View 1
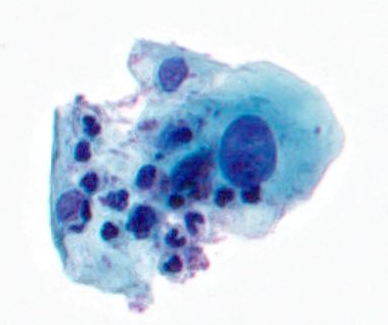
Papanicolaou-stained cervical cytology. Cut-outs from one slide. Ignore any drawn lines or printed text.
{"finding": "LSIL", "category": "epithelial cell abnormality, squamous"}
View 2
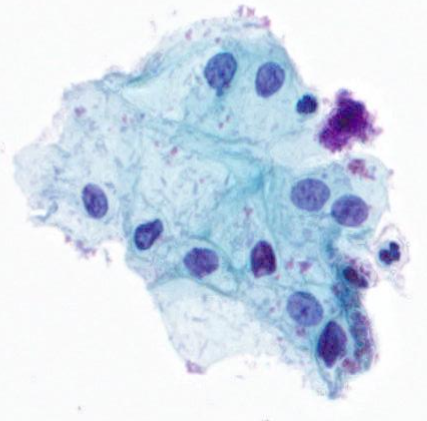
{"finding": "intermediate squamous cell(s)", "category": "normal cellular component"}
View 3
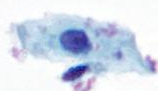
{"finding": "intermediate squamous cell(s)", "category": "normal cellular component"}
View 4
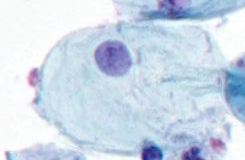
{"finding": "intermediate squamous cell(s)", "category": "normal cellular component"}
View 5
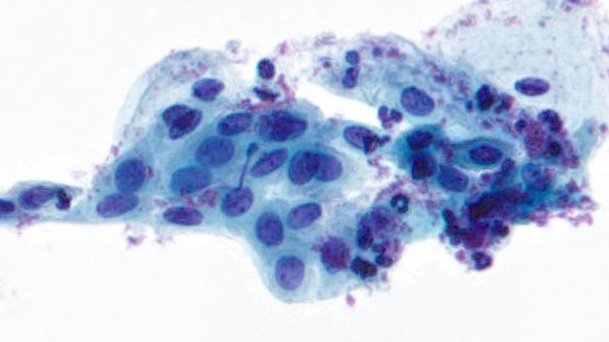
{"finding": "parabasal cell(s)", "category": "normal cellular component"}
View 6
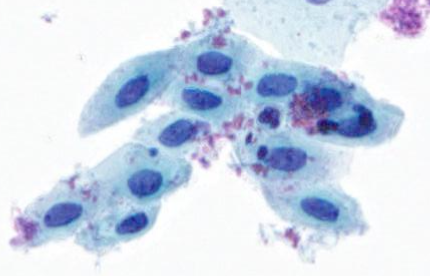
{"finding": "parabasal cell(s)", "category": "normal cellular component"}
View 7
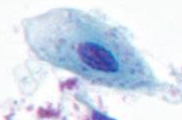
{"finding": "ASC-US", "category": "epithelial cell abnormality, squamous"}
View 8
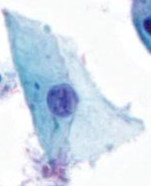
{"finding": "intermediate squamous cell(s)", "category": "normal cellular component"}